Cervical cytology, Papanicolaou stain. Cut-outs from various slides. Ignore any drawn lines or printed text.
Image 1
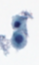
Seen here: squamous metaplasia (category: non-neoplastic finding).
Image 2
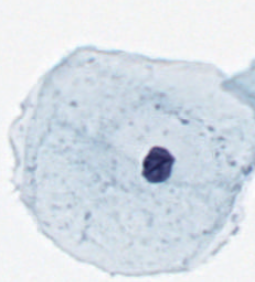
Read as intermediate squamous cell(s).
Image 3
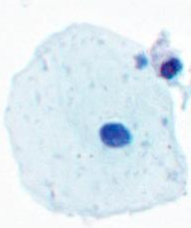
Intermediate squamous cell(s).
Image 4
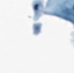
Read as Trichomonas vaginalis.
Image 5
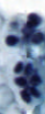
The finding here is neutrophil(s).